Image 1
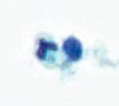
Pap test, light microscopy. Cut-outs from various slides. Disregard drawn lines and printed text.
Interpretation: neutrophil(s).
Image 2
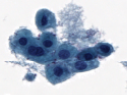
This shows squamous metaplasia.
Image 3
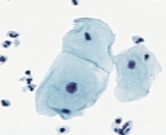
Seen here: intermediate squamous cell(s) (category: normal cellular component).
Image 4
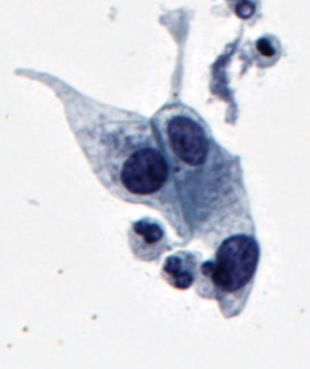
Interpretation: ASC-H.
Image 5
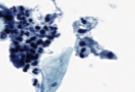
Neutrophil(s).
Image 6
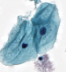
Seen here: superficial squamous cell(s) (category: normal cellular component).